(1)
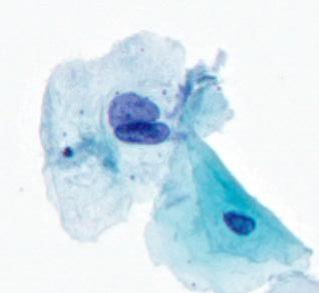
Gynecologic cytology (Pap test).
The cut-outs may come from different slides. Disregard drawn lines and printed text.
{"finding": "LSIL", "category": "epithelial cell abnormality, squamous"}
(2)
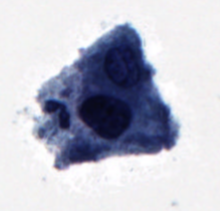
{"finding": "ASC-H", "category": "epithelial cell abnormality, squamous"}